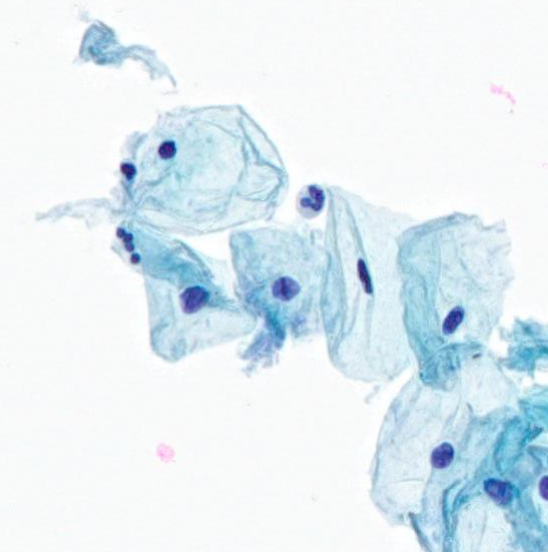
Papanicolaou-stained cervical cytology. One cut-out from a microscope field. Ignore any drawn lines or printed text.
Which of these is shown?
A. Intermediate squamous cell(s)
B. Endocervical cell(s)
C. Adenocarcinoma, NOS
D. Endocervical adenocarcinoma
A. Intermediate squamous cell(s)